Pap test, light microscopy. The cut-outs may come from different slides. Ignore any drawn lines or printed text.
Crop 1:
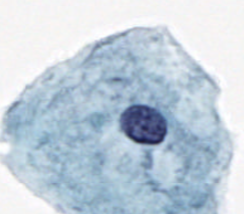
{"finding": "intermediate squamous cell(s)", "category": "normal cellular component"}
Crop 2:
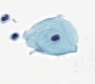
{"finding": "intermediate squamous cell(s)", "category": "normal cellular component"}
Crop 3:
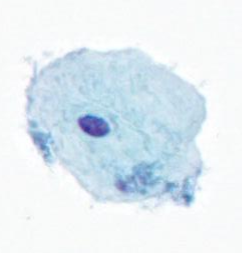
{"finding": "intermediate squamous cell(s)", "category": "normal cellular component"}
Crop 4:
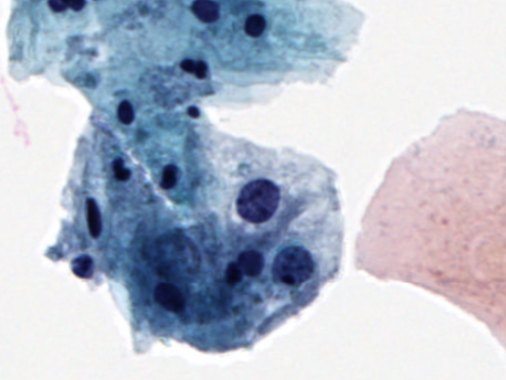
{"finding": "Gardnerella vaginalis", "category": "organism"}
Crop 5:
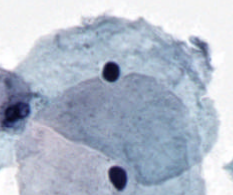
{"finding": "superficial squamous cell(s)", "category": "normal cellular component"}
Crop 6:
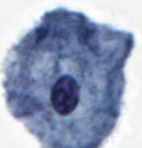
{"finding": "Gardnerella vaginalis", "category": "organism"}